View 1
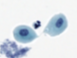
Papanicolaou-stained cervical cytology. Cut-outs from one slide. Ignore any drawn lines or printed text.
Seen here: squamous metaplasia (category: non-neoplastic finding).
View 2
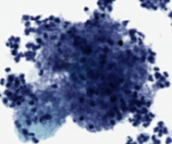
The finding here is polymorphonuclear neutrophil(s).
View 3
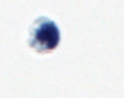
Read as polymorphonuclear neutrophil(s).
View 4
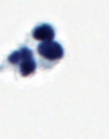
Read as polymorphonuclear neutrophil(s).
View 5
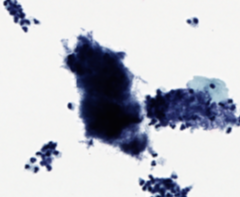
The finding here is Actinomyces spp.
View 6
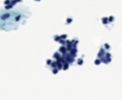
This shows polymorphonuclear neutrophil(s).